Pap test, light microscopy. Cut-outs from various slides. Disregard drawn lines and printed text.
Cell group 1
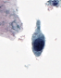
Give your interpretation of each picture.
This shows LSIL.
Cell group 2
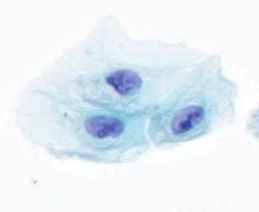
This shows intermediate squamous cell(s).
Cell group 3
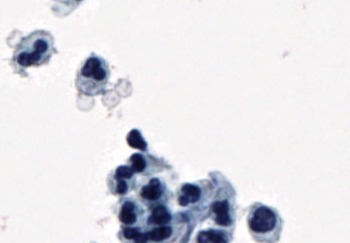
Neutrophil(s).
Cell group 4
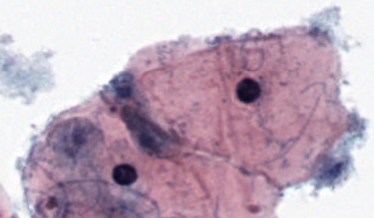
This shows superficial squamous cell(s).